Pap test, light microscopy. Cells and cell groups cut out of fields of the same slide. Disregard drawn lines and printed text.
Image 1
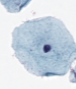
Finding: intermediate squamous cell(s)
Category: normal cellular component
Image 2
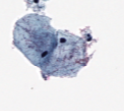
Finding: intermediate squamous cell(s)
Category: normal cellular component
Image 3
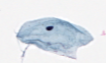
Finding: intermediate squamous cell(s)
Category: normal cellular component
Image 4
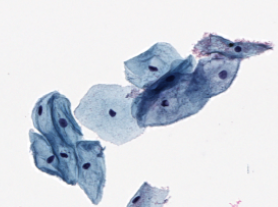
Finding: intermediate squamous cell(s)
Category: normal cellular component